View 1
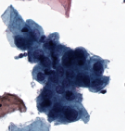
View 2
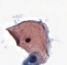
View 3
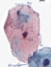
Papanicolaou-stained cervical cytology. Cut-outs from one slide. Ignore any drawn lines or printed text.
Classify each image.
View 1: atypical squamous cells, cannot exclude HSIL (ASC-H)
View 2: superficial squamous cell(s)
View 3: superficial squamous cell(s)